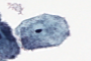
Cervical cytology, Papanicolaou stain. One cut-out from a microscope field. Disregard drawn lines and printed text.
Finding: shift in flora suggestive of bacterial vaginosis
Category: organism